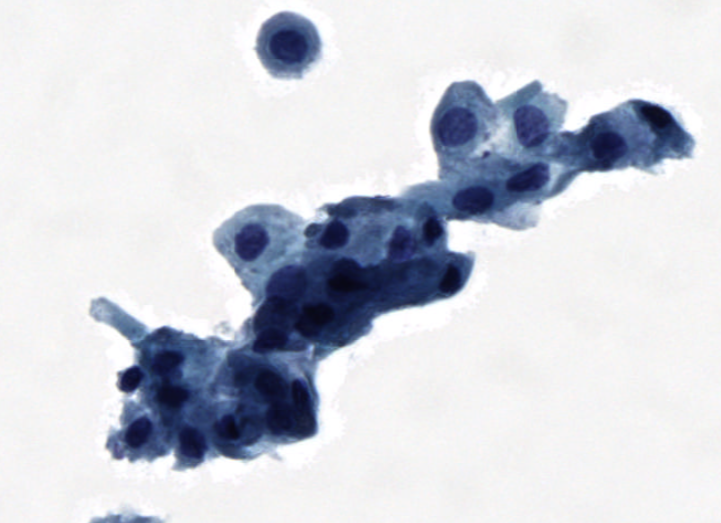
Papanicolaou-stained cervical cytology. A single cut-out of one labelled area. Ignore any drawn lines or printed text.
This shows parabasal cell(s).